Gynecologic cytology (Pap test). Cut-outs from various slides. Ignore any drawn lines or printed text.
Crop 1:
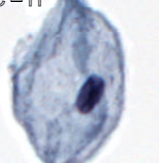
This shows intermediate squamous cell(s).
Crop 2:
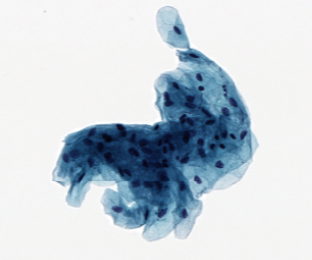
Intermediate squamous cell(s).
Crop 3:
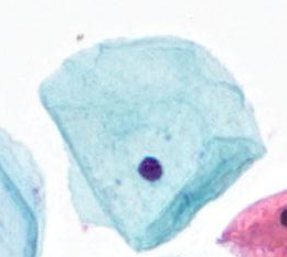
Interpretation: superficial squamous cell(s).
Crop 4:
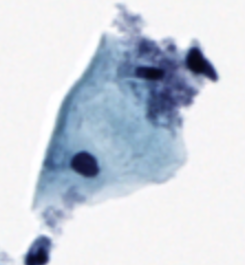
The finding here is intermediate squamous cell(s).
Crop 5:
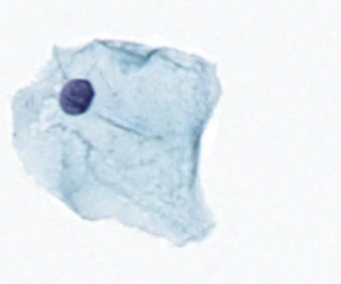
Seen here: intermediate squamous cell(s) (category: normal cellular component).
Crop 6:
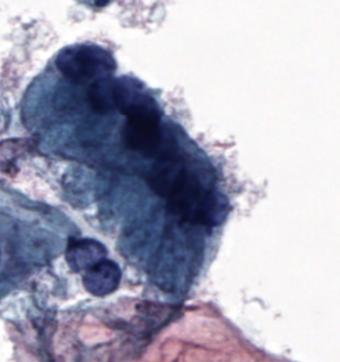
Read as endocervical glandular cell(s).